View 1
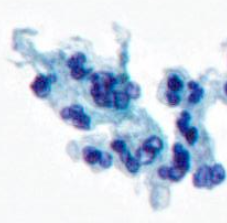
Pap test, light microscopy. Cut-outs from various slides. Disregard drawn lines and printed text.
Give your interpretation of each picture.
Interpretation: polymorphonuclear neutrophil(s).
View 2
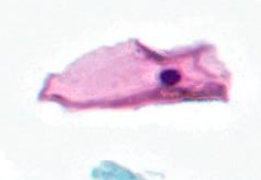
This shows superficial squamous cell(s).